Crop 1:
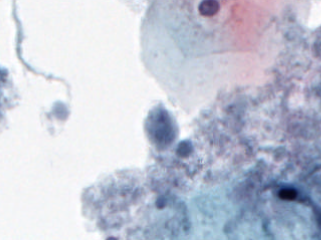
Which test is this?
Pap test, light microscopy.
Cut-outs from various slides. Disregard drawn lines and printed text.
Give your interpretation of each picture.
Trichomonas vaginalis.
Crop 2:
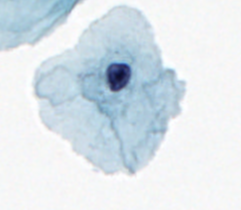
Read as intermediate squamous cell(s).
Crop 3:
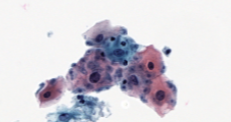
Squamous cell(s) with repair.
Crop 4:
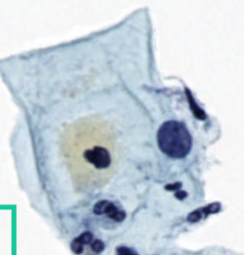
The finding here is superficial squamous cell(s).
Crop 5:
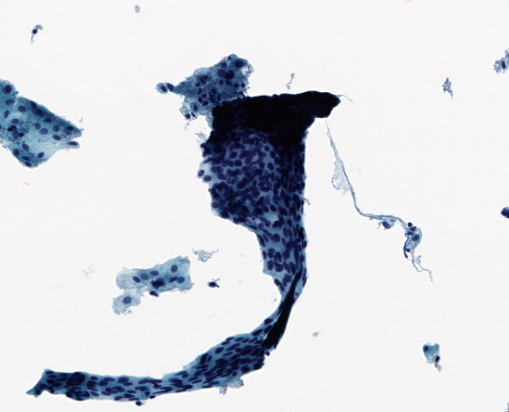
This shows parabasal cell(s).